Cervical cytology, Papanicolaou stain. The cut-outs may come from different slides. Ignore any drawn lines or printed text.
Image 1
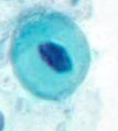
Finding: squamous metaplasia
Category: non-neoplastic finding
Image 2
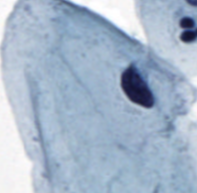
Finding: superficial squamous cell(s)
Category: normal cellular component
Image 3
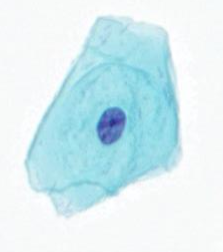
Finding: intermediate squamous cell(s)
Category: normal cellular component
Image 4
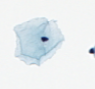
Finding: intermediate squamous cell(s)
Category: normal cellular component